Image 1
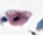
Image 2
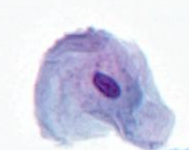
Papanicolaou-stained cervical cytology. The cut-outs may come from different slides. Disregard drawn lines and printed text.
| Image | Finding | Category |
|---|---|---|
| 1 | superficial squamous cell(s) | normal cellular component |
| 2 | intermediate squamous cell(s) | normal cellular component |